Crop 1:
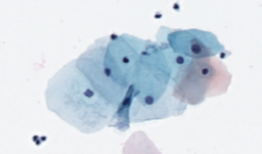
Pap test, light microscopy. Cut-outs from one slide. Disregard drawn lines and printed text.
Finding: intermediate squamous cell(s)
Category: normal cellular component
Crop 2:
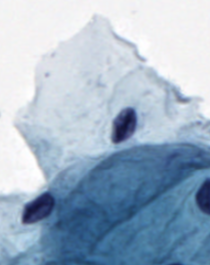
Finding: intermediate squamous cell(s)
Category: normal cellular component
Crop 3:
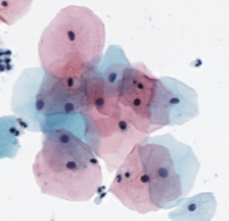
Finding: intermediate squamous cell(s)
Category: normal cellular component
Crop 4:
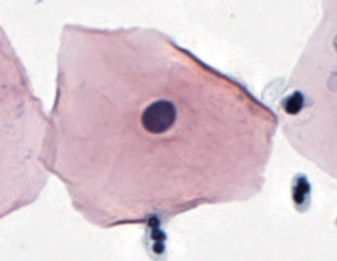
Finding: intermediate squamous cell(s)
Category: normal cellular component